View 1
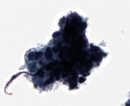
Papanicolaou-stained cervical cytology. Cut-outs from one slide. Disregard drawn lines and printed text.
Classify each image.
Interpretation: high-grade squamous intraepithelial lesion (HSIL).
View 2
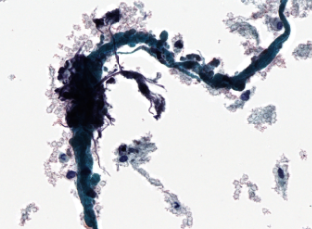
Read as high-grade squamous intraepithelial lesion (HSIL).